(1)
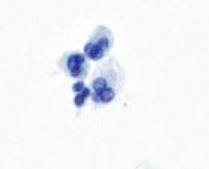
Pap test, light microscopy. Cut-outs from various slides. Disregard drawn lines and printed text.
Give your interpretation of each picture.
Neutrophil(s).
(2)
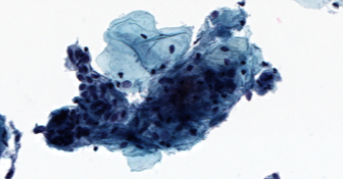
Seen here: ASC-US (category: epithelial cell abnormality, squamous).
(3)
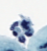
Read as neutrophil(s).
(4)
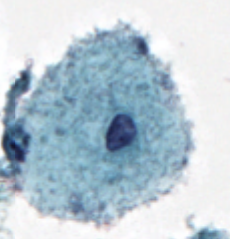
The finding here is intermediate squamous cell(s).
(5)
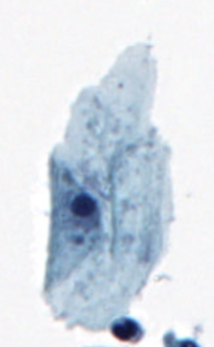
Interpretation: superficial squamous cell(s).
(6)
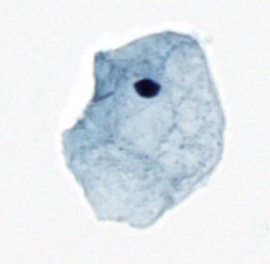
Superficial squamous cell(s).
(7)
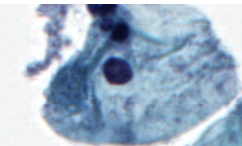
Seen here: Gardnerella vaginalis (shift in flora suggestive of bacterial vaginosis) (category: organism).
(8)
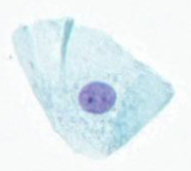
Seen here: intermediate squamous cell(s) (category: normal cellular component).